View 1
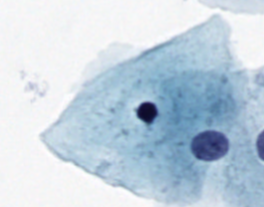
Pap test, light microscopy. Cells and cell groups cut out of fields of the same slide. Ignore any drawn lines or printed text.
Seen here: superficial squamous cell(s) (category: normal cellular component).
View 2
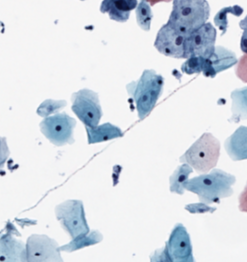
The finding here is fungal organisms morphologically consistent with Candida spp.
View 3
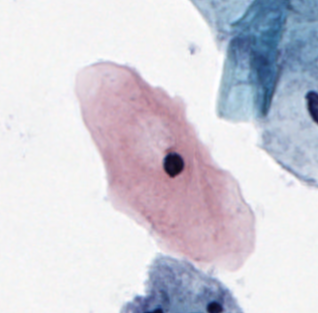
Superficial squamous cell(s). Category: normal cellular component.